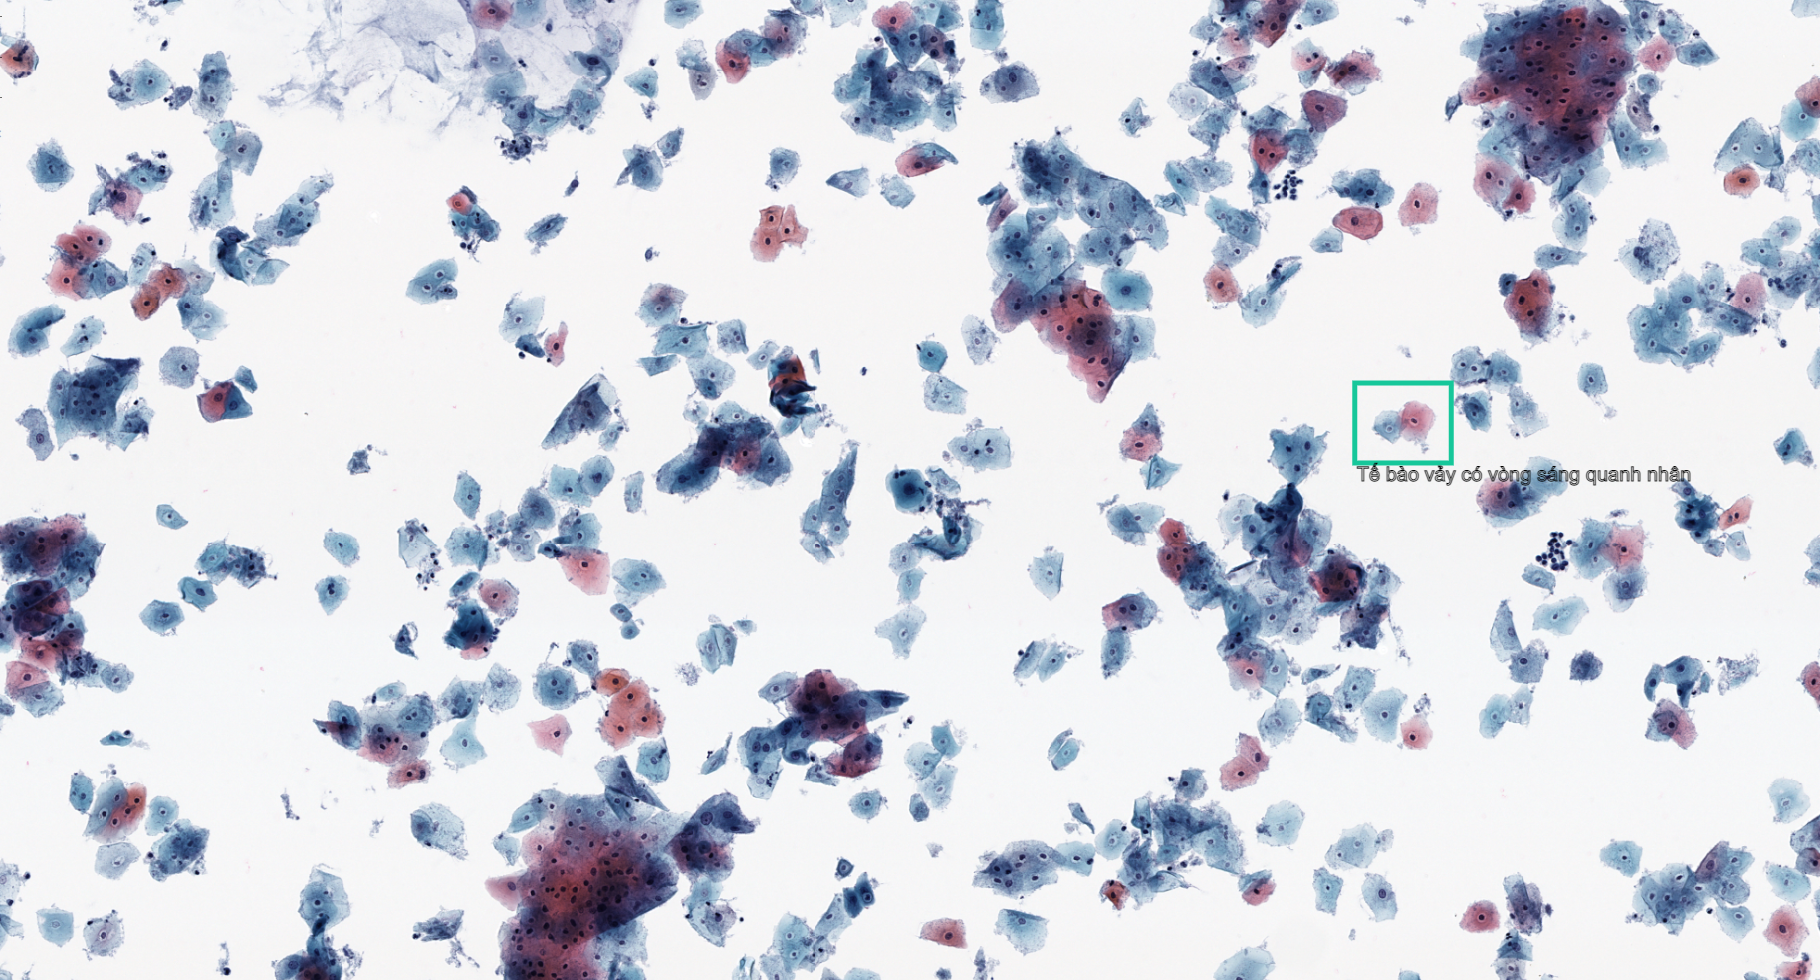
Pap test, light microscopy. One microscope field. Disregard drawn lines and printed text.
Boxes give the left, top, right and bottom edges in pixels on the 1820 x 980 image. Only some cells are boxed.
Squamous cell(s) with a perinuclear halo at left=126, top=482, right=215, bottom=555
Squamous cell(s) with a perinuclear halo at left=847, top=589, right=955, bottom=682
Squamous cell(s) with a perinuclear halo at left=930, top=302, right=1025, bottom=388
Squamous cell(s) with a perinuclear halo at left=1355, top=383, right=1451, bottom=463